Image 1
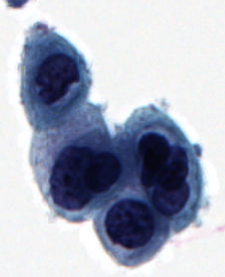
Gynecologic cytology (Pap test).
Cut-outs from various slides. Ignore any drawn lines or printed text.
High-grade squamous intraepithelial lesion (HSIL).
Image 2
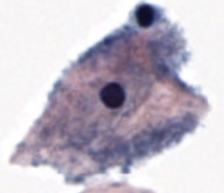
Gardnerella vaginalis (shift in flora suggestive of bacterial vaginosis).
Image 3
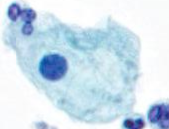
Intermediate squamous cell(s).
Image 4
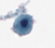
This shows parabasal cell(s).
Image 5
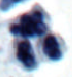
Interpretation: neutrophil(s).
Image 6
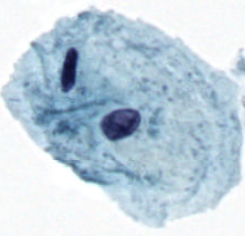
Intermediate squamous cell(s). Category: normal cellular component.
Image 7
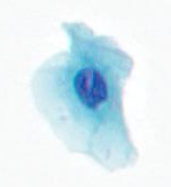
Intermediate squamous cell(s).
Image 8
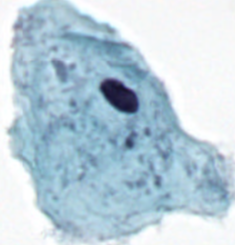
Interpretation: superficial squamous cell(s).